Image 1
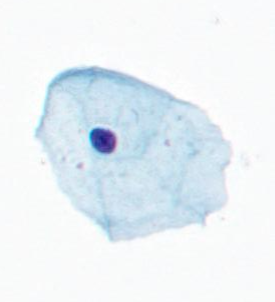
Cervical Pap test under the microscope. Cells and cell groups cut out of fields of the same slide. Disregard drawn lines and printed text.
Finding: intermediate squamous cell(s)
Category: normal cellular component
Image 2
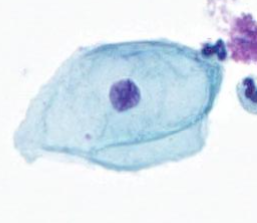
Finding: intermediate squamous cell(s)
Category: normal cellular component